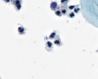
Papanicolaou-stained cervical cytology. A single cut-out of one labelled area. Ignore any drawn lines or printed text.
Interpretation: neutrophil(s).